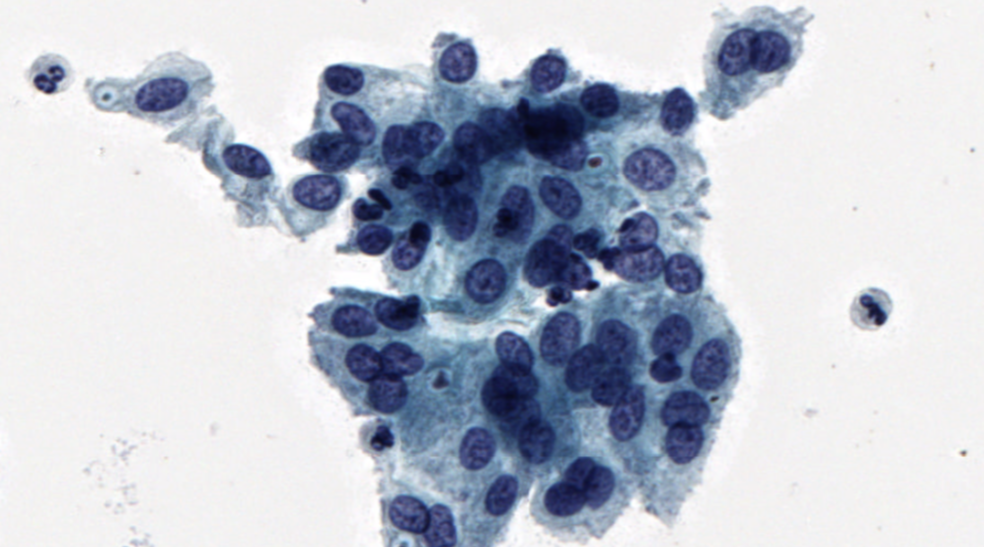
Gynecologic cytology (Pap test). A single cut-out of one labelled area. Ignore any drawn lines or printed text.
Finding: atypical squamous cells, cannot exclude HSIL (ASC-H)
Category: epithelial cell abnormality, squamous